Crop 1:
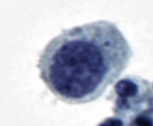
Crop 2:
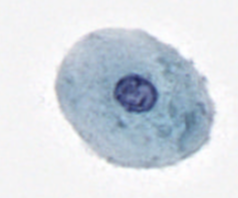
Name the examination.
Papanicolaou-stained cervical cytology.
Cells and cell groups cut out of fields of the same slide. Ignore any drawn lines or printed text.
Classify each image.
Crop 1: high-grade squamous intraepithelial lesion (HSIL)
Crop 2: parabasal cell(s)